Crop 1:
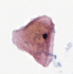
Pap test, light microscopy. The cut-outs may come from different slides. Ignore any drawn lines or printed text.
The finding here is superficial squamous cell(s).
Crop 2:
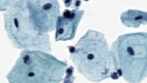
The finding here is intermediate squamous cell(s).
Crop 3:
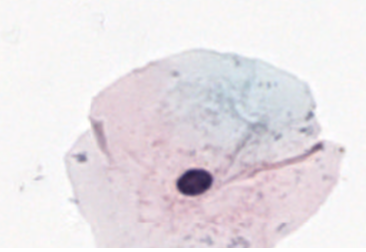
Seen here: superficial squamous cell(s) (category: normal cellular component).
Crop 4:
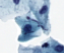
Seen here: fungal organisms morphologically consistent with Candida spp. (category: organism).
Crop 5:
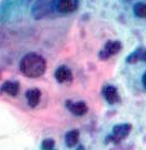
Read as superficial squamous cell(s).